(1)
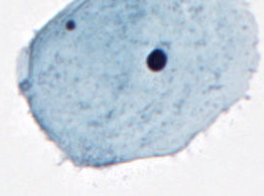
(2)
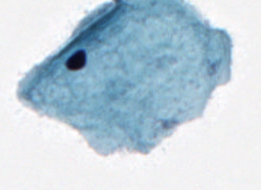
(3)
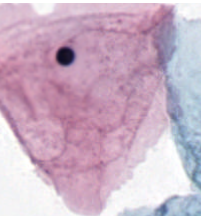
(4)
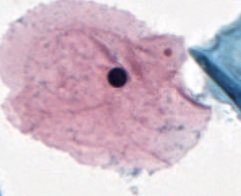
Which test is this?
Cervical Pap test under the microscope.
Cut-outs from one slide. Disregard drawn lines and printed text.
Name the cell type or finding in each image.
Image 1: superficial squamous cell(s)
Image 2: superficial squamous cell(s)
Image 3: superficial squamous cell(s)
Image 4: superficial squamous cell(s)